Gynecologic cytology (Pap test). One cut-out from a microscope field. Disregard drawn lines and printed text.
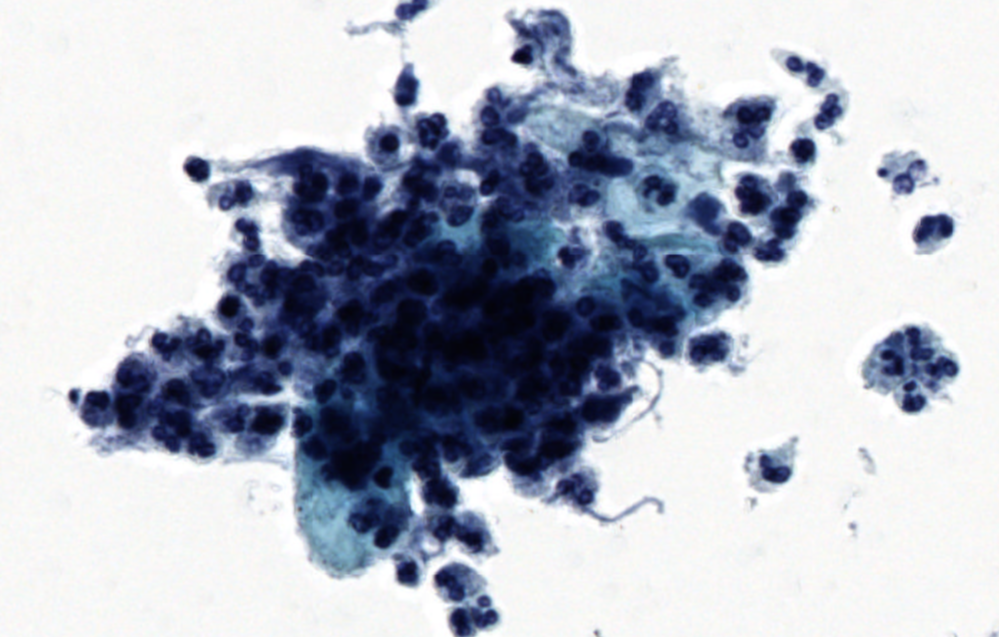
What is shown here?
Polymorphonuclear neutrophil(s).